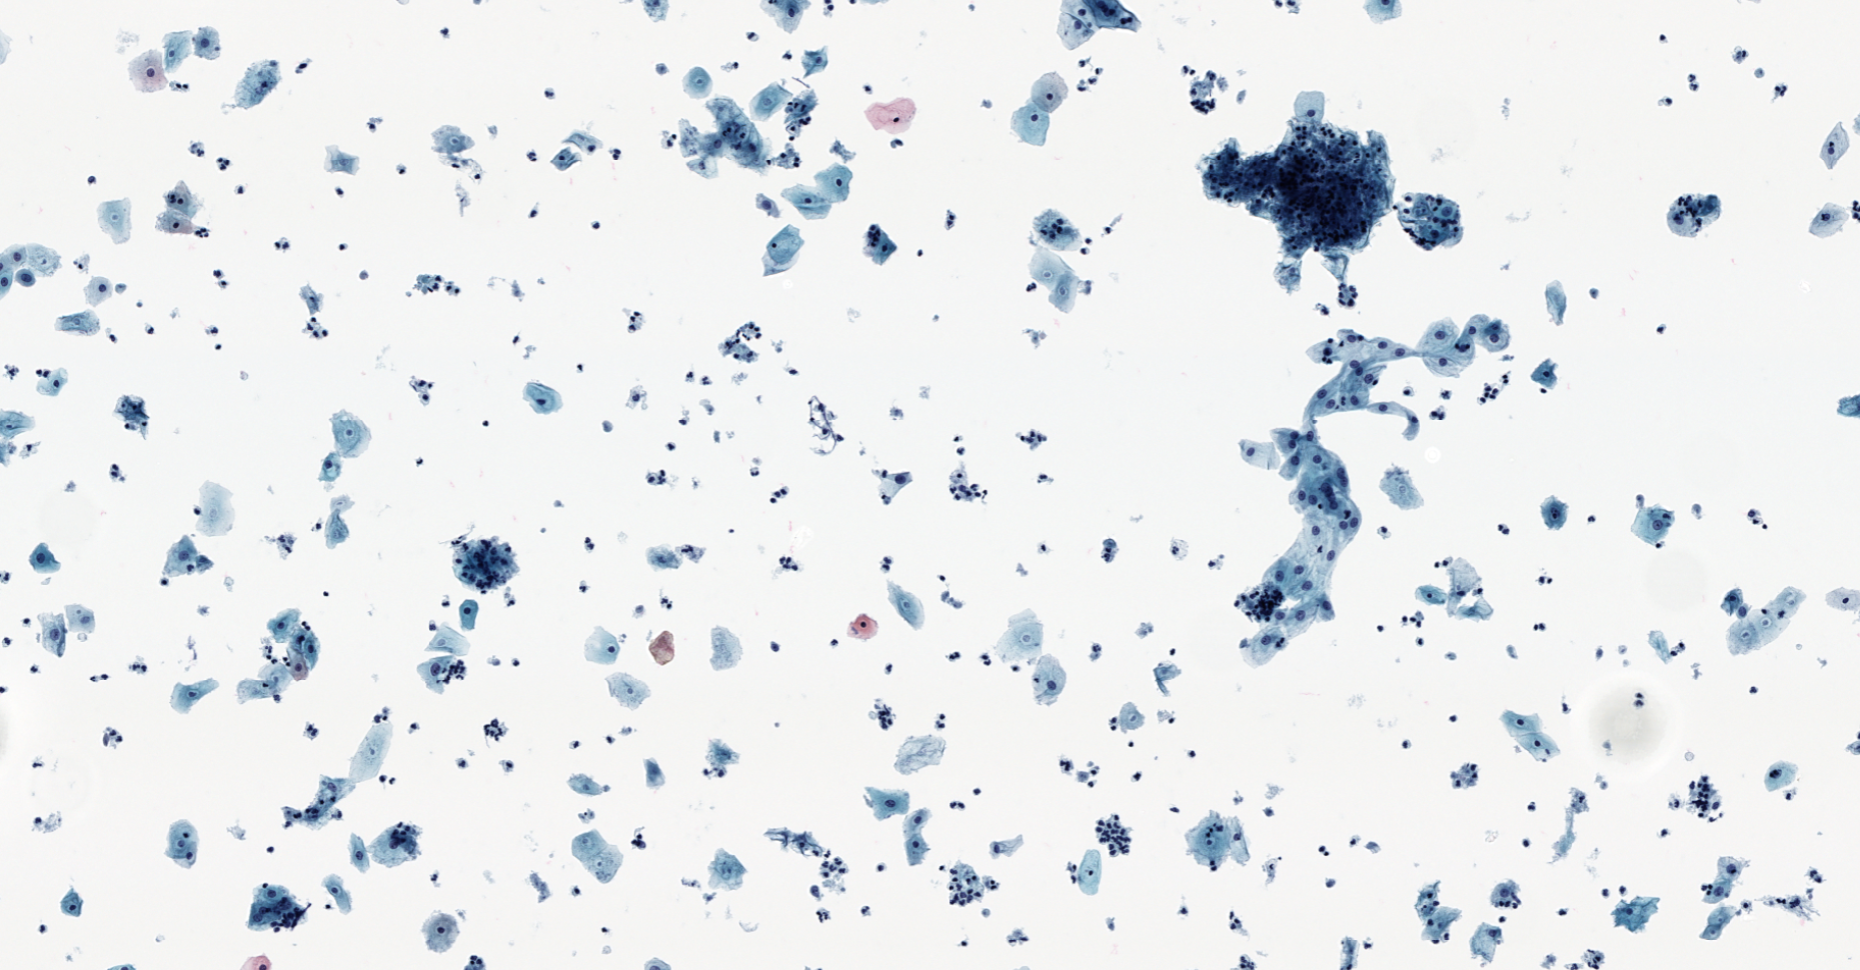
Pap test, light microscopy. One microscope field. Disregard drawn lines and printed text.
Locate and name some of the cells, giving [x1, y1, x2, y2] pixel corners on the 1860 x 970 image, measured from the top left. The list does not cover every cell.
Squamous cell(s) with repair at [852, 455, 928, 524]